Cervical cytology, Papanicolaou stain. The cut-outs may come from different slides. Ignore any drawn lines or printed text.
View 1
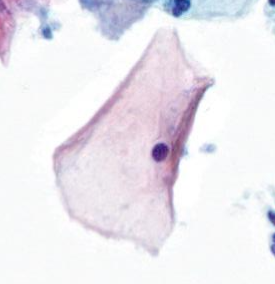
The finding here is superficial squamous cell(s).
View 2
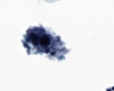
Low-grade squamous intraepithelial lesion (LSIL). Category: epithelial cell abnormality, squamous.